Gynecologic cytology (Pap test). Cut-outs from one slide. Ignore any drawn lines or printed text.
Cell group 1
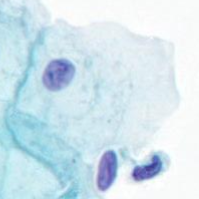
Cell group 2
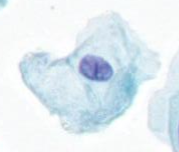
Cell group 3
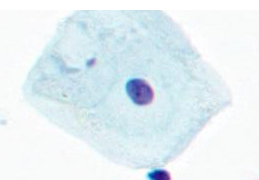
Cell group 1: intermediate squamous cell(s)
Cell group 2: atypical squamous cells of undetermined significance (ASC-US)
Cell group 3: intermediate squamous cell(s)